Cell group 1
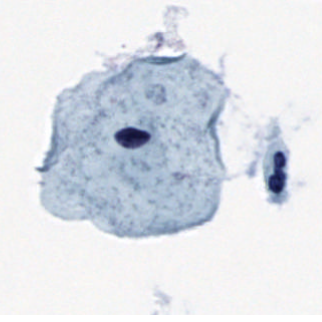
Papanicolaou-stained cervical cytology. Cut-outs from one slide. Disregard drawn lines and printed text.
{"finding": "intermediate squamous cell(s)", "category": "normal cellular component"}
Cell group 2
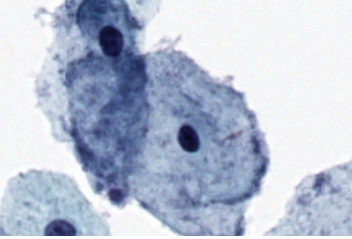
{"finding": "Gardnerella vaginalis", "category": "organism"}
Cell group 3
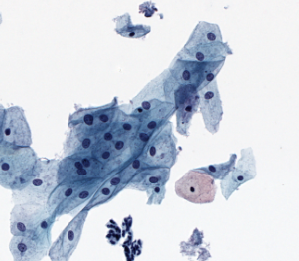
{"finding": "intermediate squamous cell(s)", "category": "normal cellular component"}
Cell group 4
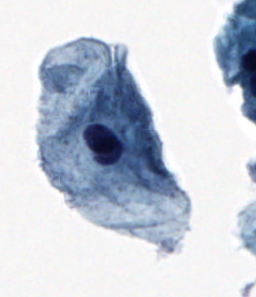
{"finding": "intermediate squamous cell(s)", "category": "normal cellular component"}